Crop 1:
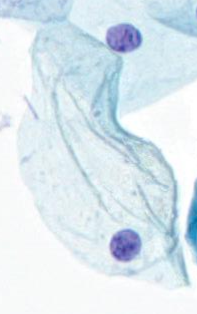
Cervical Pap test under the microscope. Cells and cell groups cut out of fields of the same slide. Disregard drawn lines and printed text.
{"finding": "ASC-US", "category": "epithelial cell abnormality, squamous"}
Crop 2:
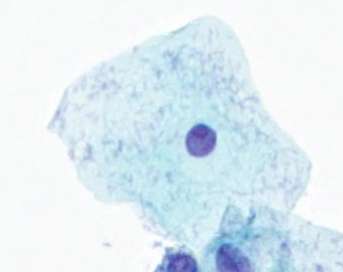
{"finding": "ASC-US", "category": "epithelial cell abnormality, squamous"}